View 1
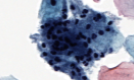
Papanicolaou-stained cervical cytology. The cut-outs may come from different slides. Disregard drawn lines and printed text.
Read as neutrophil(s).
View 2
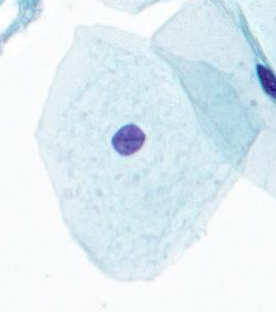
Seen here: intermediate squamous cell(s) (category: normal cellular component).
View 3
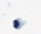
Neutrophil(s).
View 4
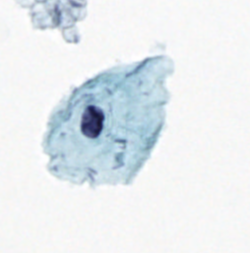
Intermediate squamous cell(s). Category: normal cellular component.
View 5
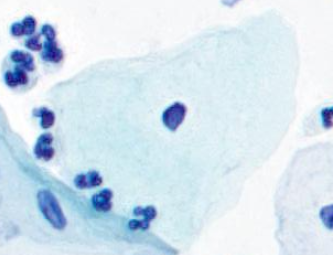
Seen here: superficial squamous cell(s) (category: normal cellular component).